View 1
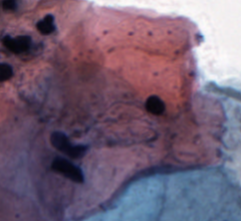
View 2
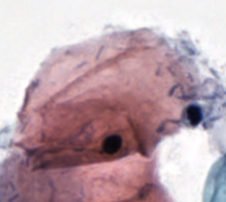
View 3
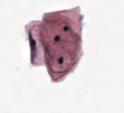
Papanicolaou-stained cervical cytology.
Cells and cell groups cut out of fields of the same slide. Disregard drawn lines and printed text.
View 1: superficial squamous cell(s)
View 2: superficial squamous cell(s)
View 3: superficial squamous cell(s)